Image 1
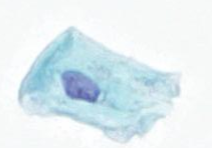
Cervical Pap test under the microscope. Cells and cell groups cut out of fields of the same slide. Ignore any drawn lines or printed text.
Intermediate squamous cell(s).
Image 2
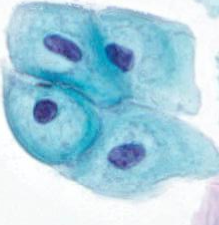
Intermediate squamous cell(s). Category: normal cellular component.